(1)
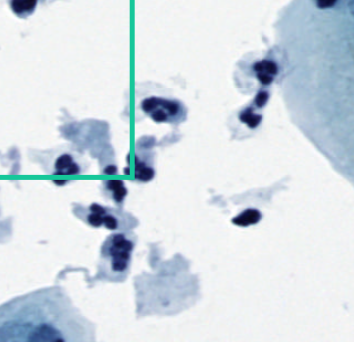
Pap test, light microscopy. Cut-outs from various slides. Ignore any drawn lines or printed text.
Read as polymorphonuclear neutrophil(s).
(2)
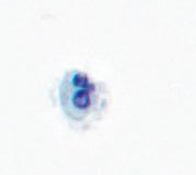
This shows polymorphonuclear neutrophil(s).
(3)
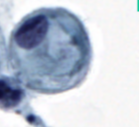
Parabasal cell(s).
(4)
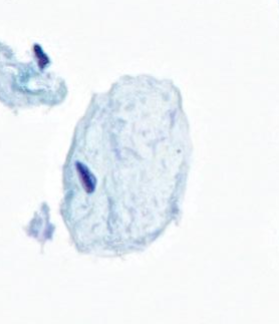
Read as superficial squamous cell(s).
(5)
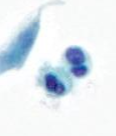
Read as polymorphonuclear neutrophil(s).